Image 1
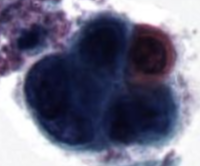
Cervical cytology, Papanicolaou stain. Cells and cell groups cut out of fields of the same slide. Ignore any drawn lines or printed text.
{"finding": "squamous cell carcinoma", "category": "epithelial cell abnormality, squamous"}
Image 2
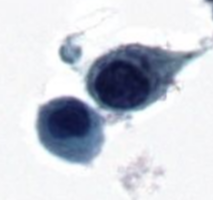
{"finding": "ASC-H", "category": "epithelial cell abnormality, squamous"}
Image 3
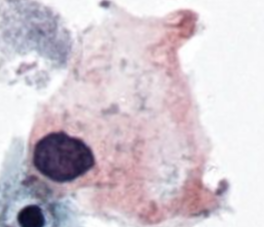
{"finding": "LSIL", "category": "epithelial cell abnormality, squamous"}
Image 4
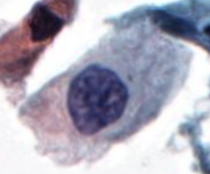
{"finding": "HSIL", "category": "epithelial cell abnormality, squamous"}